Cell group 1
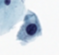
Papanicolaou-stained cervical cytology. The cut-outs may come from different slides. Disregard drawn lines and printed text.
Finding: ASC-H
Category: epithelial cell abnormality, squamous
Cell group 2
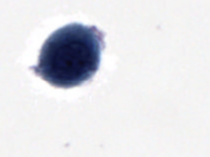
Finding: ASC-H
Category: epithelial cell abnormality, squamous
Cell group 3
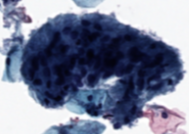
Finding: endocervical glandular cell(s)
Category: normal cellular component